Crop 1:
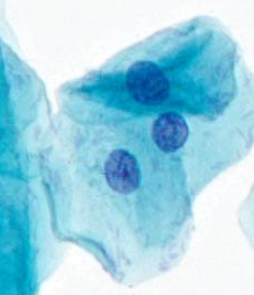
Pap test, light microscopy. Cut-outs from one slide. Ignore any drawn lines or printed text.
Read as intermediate squamous cell(s).
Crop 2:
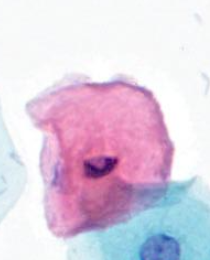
Seen here: superficial squamous cell(s) (category: normal cellular component).
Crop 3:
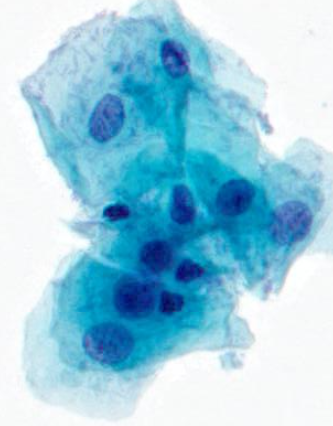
Seen here: intermediate squamous cell(s) (category: normal cellular component).